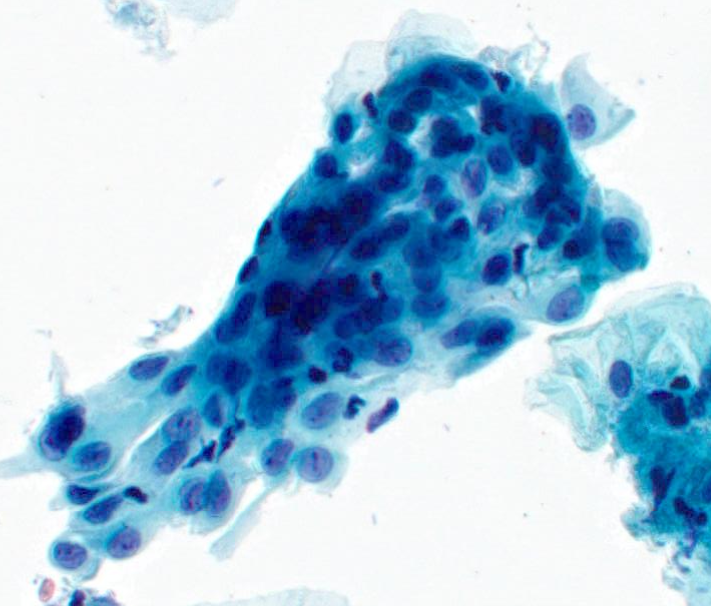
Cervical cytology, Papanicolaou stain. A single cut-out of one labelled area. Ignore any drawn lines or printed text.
This shows squamous metaplasia.